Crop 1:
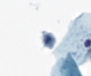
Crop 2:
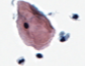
Cervical Pap test under the microscope.
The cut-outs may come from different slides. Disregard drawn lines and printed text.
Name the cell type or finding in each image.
Crop 1: Trichomonas vaginalis
Crop 2: superficial squamous cell(s)